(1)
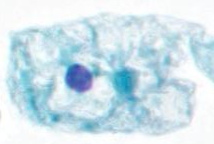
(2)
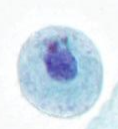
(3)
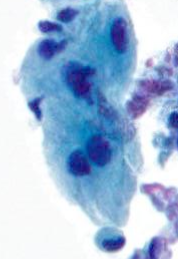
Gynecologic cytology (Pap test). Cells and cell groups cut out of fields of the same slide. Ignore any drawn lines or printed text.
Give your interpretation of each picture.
Image 1: intermediate squamous cell(s)
Image 2: parabasal cell(s)
Image 3: squamous metaplasia